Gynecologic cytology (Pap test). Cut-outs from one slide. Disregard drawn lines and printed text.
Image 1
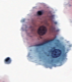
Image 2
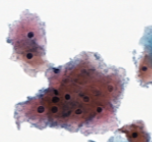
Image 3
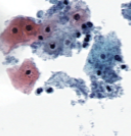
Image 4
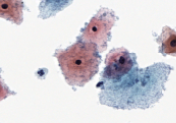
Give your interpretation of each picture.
Image 1: Gardnerella vaginalis
Image 2: Gardnerella vaginalis
Image 3: Gardnerella vaginalis
Image 4: Gardnerella vaginalis